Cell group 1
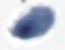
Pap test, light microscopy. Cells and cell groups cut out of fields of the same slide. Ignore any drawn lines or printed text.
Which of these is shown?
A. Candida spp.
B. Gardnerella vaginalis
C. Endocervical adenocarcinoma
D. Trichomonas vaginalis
D. Trichomonas vaginalis
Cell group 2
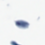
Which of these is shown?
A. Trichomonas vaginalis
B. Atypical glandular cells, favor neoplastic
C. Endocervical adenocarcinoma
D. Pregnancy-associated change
A. Trichomonas vaginalis
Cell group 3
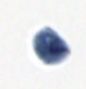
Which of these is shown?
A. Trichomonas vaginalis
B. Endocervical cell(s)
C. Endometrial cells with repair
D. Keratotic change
A. Trichomonas vaginalis